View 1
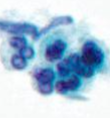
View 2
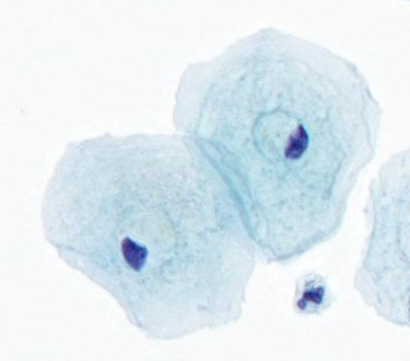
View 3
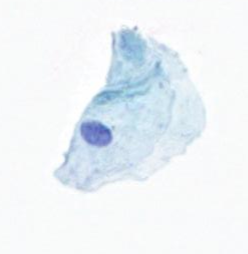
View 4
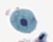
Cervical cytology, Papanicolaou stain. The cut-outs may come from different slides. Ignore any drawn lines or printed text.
View 1: polymorphonuclear neutrophil(s)
View 2: superficial squamous cell(s)
View 3: intermediate squamous cell(s)
View 4: parabasal cell(s)